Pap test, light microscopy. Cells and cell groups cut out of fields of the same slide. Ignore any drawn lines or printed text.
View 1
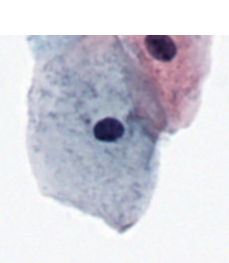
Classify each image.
The finding here is intermediate squamous cell(s).
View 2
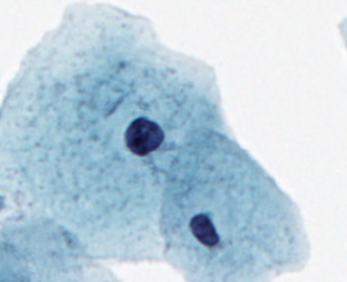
The finding here is intermediate squamous cell(s).